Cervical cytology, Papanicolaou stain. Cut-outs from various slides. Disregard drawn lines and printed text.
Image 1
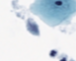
Trichomonas vaginalis. Category: organism.
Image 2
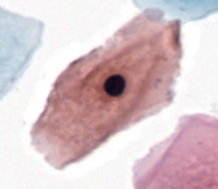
Seen here: superficial squamous cell(s) (category: normal cellular component).
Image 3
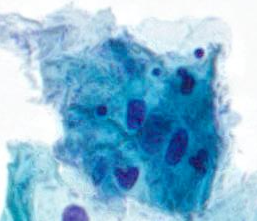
The finding here is intermediate squamous cell(s).
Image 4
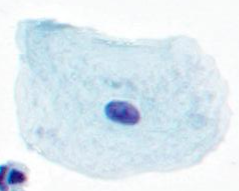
Intermediate squamous cell(s).
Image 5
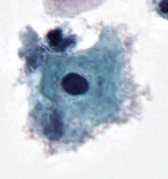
Interpretation: intermediate squamous cell(s).